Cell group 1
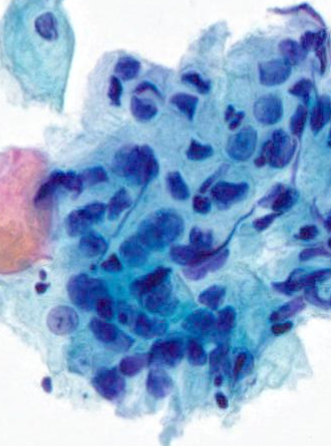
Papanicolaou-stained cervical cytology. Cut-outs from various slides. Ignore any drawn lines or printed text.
Seen here: ASC-US (category: epithelial cell abnormality, squamous).
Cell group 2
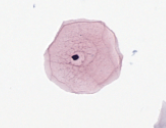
Interpretation: superficial squamous cell(s).
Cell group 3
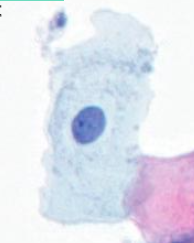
Seen here: intermediate squamous cell(s) (category: normal cellular component).
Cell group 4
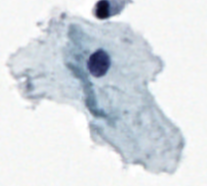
Intermediate squamous cell(s).
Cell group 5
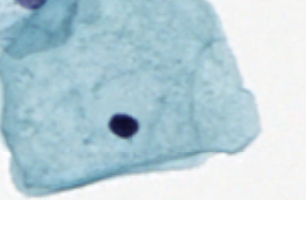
This shows superficial squamous cell(s).